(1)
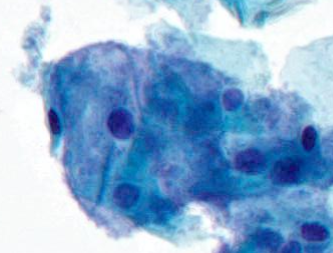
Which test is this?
Papanicolaou-stained cervical cytology.
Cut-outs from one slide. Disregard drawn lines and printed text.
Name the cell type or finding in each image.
Seen here: Gardnerella vaginalis (shift in flora suggestive of bacterial vaginosis) (category: organism).
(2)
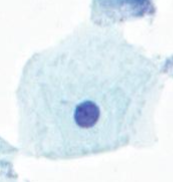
This shows intermediate squamous cell(s).
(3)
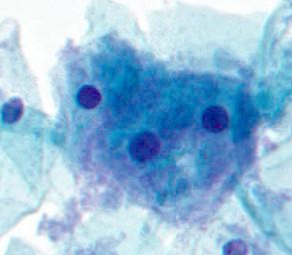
Interpretation: Gardnerella vaginalis (shift in flora suggestive of bacterial vaginosis).
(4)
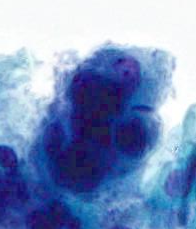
This shows endocervical glandular cell(s).
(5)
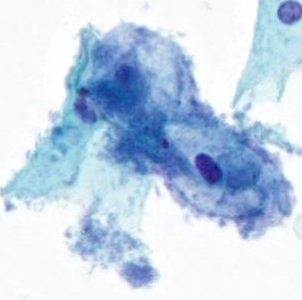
Read as Gardnerella vaginalis (shift in flora suggestive of bacterial vaginosis).
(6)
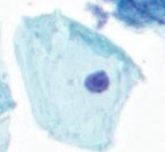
Read as intermediate squamous cell(s).